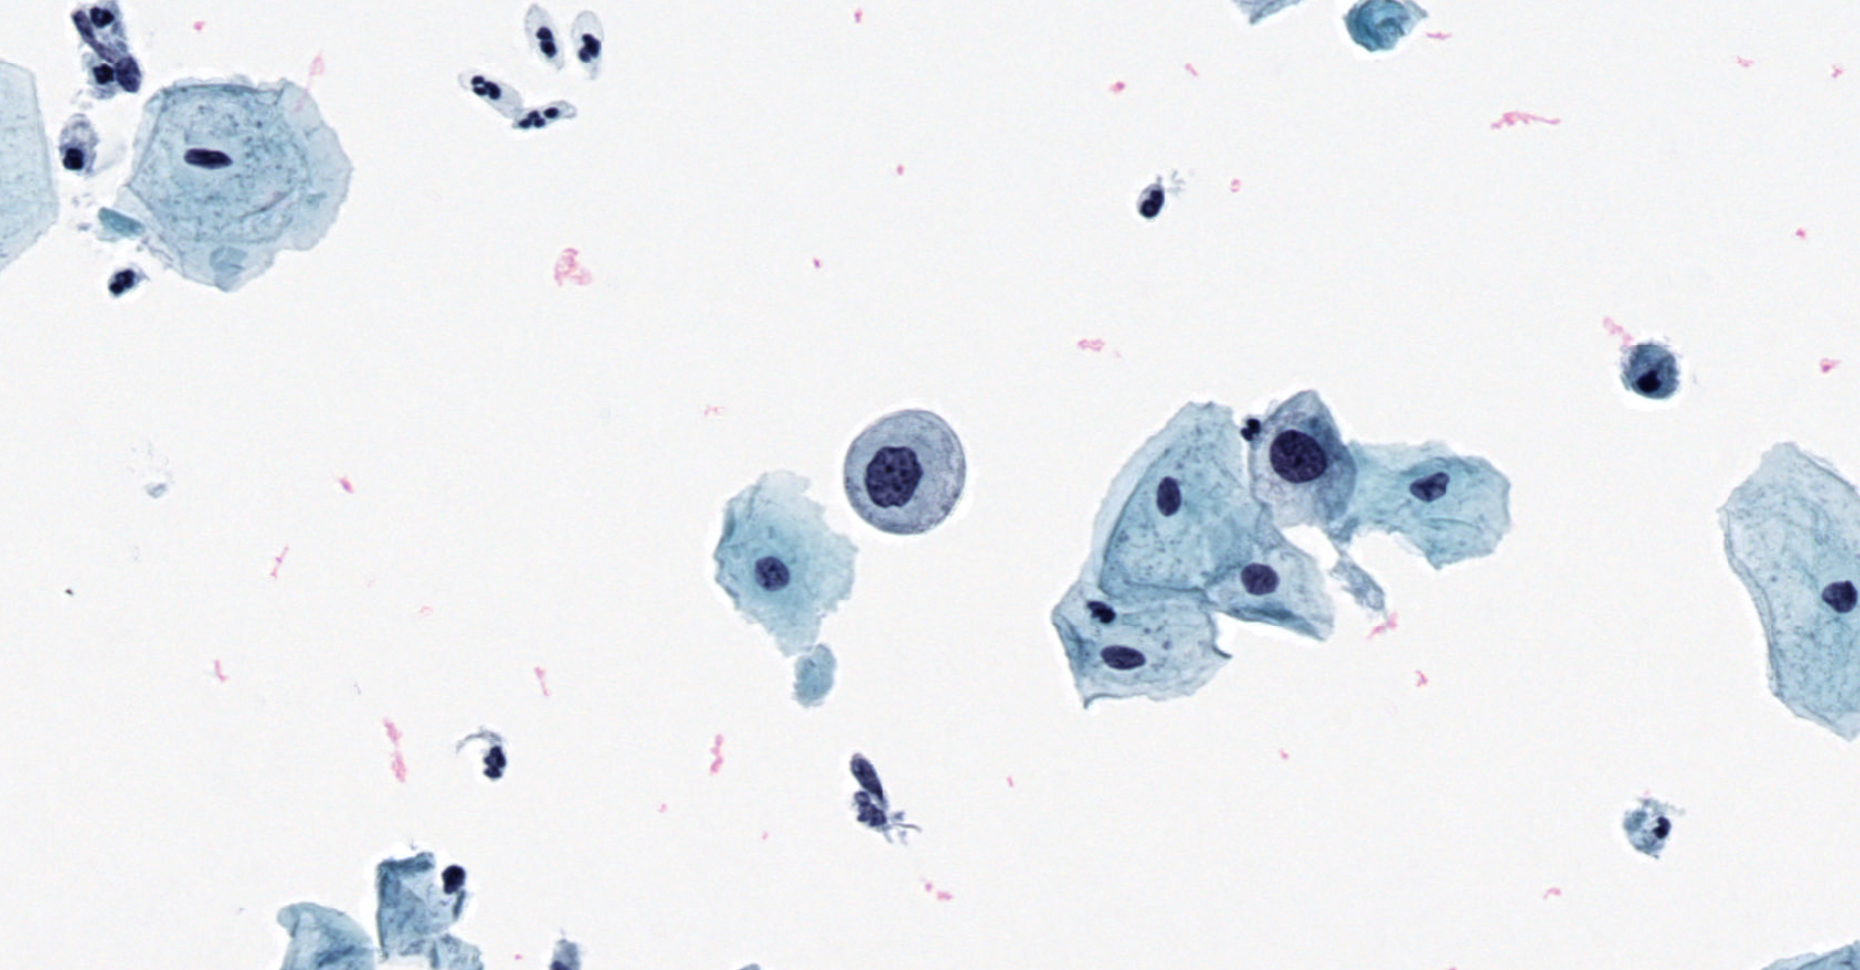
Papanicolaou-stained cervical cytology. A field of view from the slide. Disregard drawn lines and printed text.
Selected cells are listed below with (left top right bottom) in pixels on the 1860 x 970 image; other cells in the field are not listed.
1. Intermediate squamous cell(s): (76 40 415 331)
2. ASC-H: (780 375 1012 582)
3. Intermediate squamous cell(s): (1049 576 1268 740)
4. Atypical squamous cells of undetermined significance (ASC-US): (1224 372 1377 534)